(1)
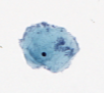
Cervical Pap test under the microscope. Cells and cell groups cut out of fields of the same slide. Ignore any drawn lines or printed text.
Interpretation: Gardnerella vaginalis.
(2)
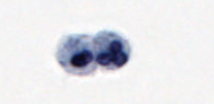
This shows neutrophil(s).
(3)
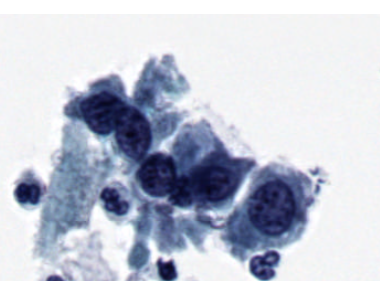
The finding here is ASC-H.